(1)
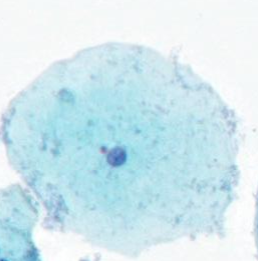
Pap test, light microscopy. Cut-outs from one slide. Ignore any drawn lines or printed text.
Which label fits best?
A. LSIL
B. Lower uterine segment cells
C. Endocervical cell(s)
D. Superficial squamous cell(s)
D. Superficial squamous cell(s)
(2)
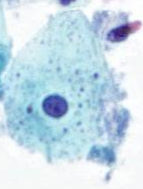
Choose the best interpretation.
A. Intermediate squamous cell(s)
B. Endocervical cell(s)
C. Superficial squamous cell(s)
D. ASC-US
A. Intermediate squamous cell(s)